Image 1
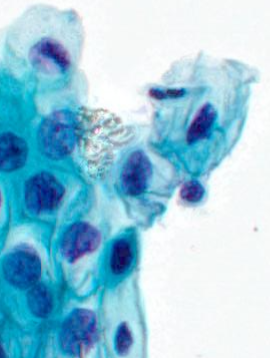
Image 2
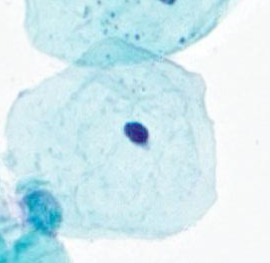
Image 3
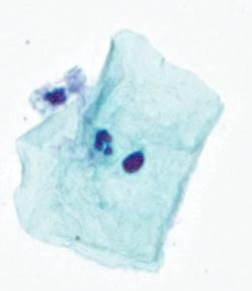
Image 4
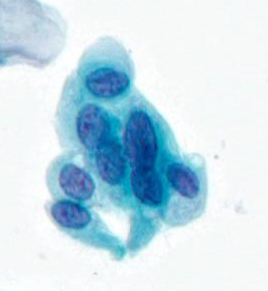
Cervical Pap test under the microscope.
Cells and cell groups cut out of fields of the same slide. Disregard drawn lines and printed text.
Image 1: LSIL
Image 2: superficial squamous cell(s)
Image 3: superficial squamous cell(s)
Image 4: squamous metaplasia